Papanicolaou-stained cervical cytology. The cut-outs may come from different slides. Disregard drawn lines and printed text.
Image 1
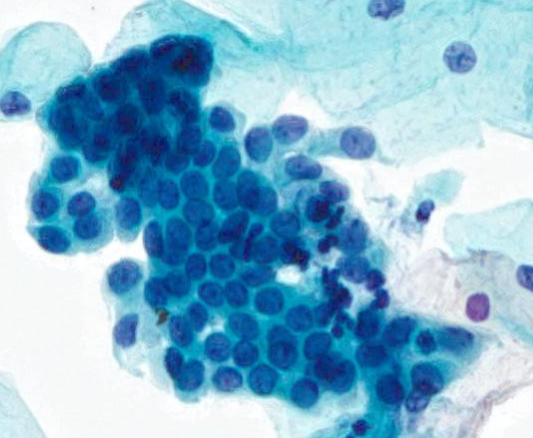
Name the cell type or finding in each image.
Read as endocervical cell(s).
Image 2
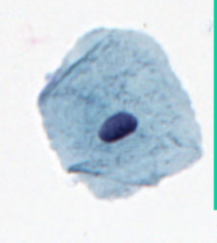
Seen here: intermediate squamous cell(s) (category: normal cellular component).
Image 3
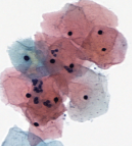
The finding here is superficial squamous cell(s).